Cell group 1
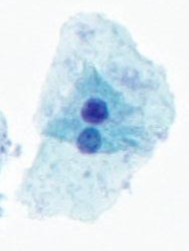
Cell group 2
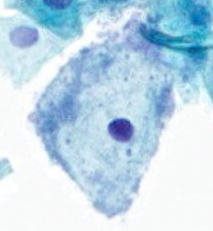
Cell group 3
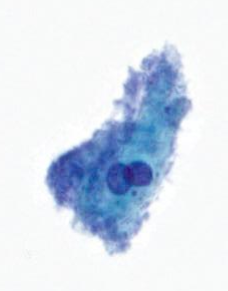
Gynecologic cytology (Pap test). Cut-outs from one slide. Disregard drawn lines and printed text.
Cell group 1: intermediate squamous cell(s)
Cell group 2: shift in flora suggestive of bacterial vaginosis
Cell group 3: shift in flora suggestive of bacterial vaginosis